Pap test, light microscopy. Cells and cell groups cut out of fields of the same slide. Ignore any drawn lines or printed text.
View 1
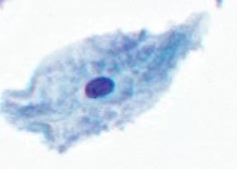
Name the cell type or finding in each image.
Read as Gardnerella vaginalis (shift in flora suggestive of bacterial vaginosis).
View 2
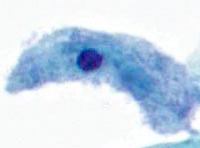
Gardnerella vaginalis (shift in flora suggestive of bacterial vaginosis). Category: organism.
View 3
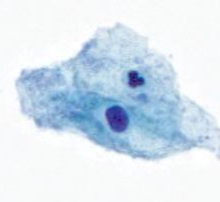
Seen here: Gardnerella vaginalis (shift in flora suggestive of bacterial vaginosis) (category: organism).
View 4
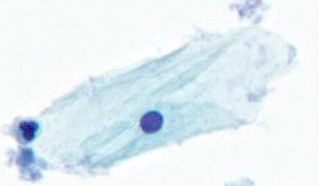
This shows intermediate squamous cell(s).
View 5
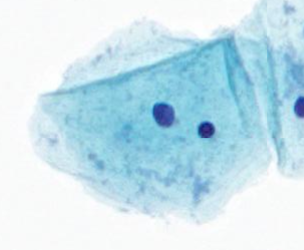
The finding here is intermediate squamous cell(s).